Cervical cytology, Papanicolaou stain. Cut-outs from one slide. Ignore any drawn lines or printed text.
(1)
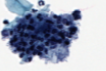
Neutrophil(s).
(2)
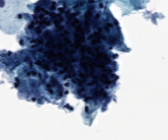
Read as neutrophil(s).
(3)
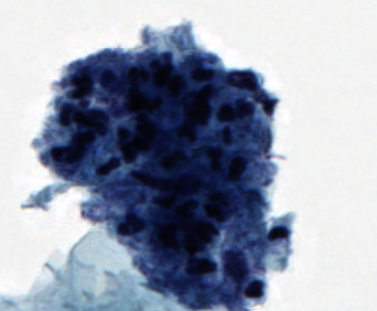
Neutrophil(s).
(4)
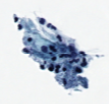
Neutrophil(s).